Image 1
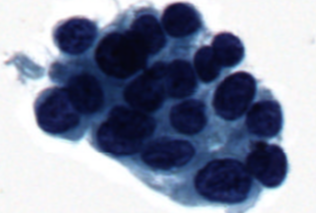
Cervical Pap test under the microscope.
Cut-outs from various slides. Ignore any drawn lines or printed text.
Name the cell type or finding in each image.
This shows endocervical adenocarcinoma.
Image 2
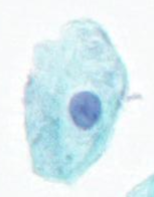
The finding here is intermediate squamous cell(s).